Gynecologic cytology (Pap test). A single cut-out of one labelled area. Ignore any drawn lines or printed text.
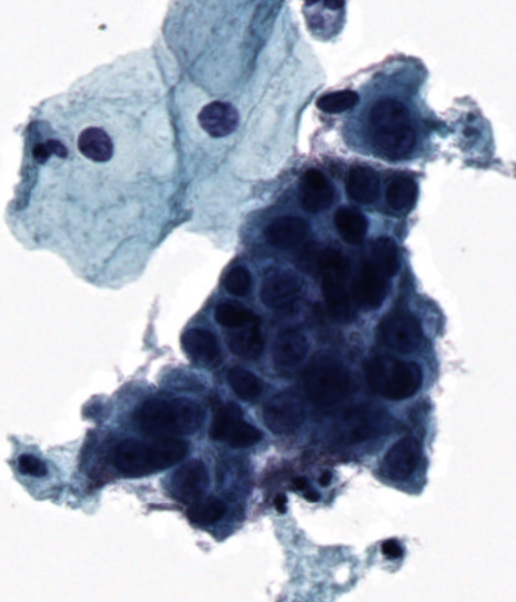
Finding: squamous metaplasia
Category: non-neoplastic finding